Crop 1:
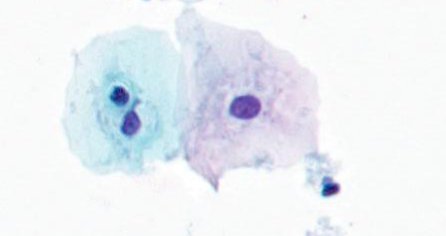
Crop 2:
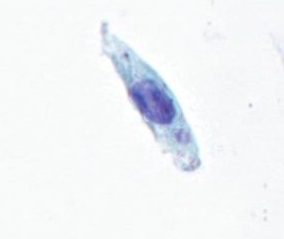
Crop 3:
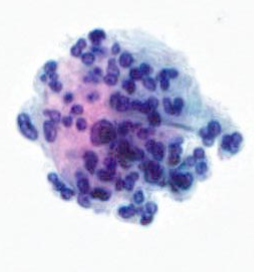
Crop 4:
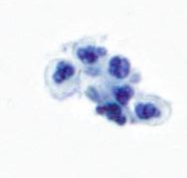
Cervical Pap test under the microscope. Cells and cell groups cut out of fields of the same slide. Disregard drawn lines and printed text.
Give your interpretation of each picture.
Crop 1: intermediate squamous cell(s)
Crop 2: endocervical cell(s)
Crop 3: neutrophil(s)
Crop 4: neutrophil(s)